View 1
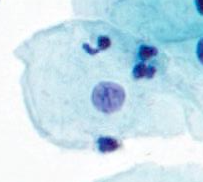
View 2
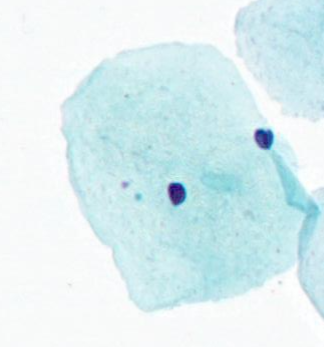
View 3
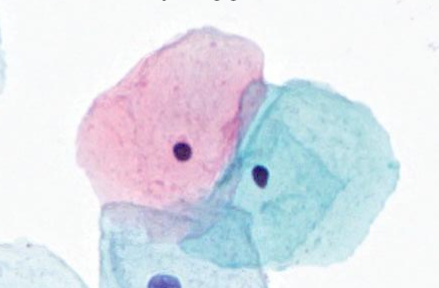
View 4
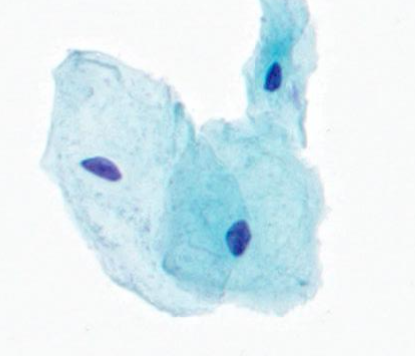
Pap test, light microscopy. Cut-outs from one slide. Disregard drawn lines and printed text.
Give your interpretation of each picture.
View 1: intermediate squamous cell(s)
View 2: superficial squamous cell(s)
View 3: superficial squamous cell(s)
View 4: intermediate squamous cell(s)